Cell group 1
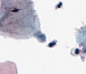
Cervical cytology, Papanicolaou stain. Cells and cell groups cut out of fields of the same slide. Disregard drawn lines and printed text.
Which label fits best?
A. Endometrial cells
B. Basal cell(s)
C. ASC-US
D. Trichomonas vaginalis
D. Trichomonas vaginalis
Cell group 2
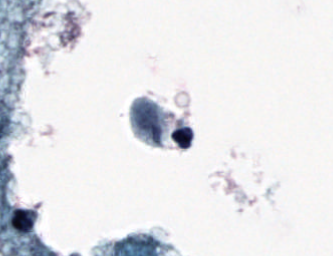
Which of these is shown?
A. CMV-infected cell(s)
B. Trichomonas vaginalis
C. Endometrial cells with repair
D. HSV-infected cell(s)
B. Trichomonas vaginalis